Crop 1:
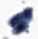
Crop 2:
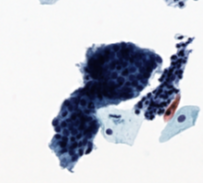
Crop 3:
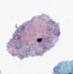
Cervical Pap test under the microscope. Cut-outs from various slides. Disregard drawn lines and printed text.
Crop 1: atypical glandular cells, NOS
Crop 2: endocervical glandular cell(s)
Crop 3: superficial squamous cell(s)